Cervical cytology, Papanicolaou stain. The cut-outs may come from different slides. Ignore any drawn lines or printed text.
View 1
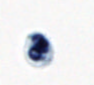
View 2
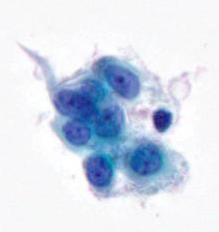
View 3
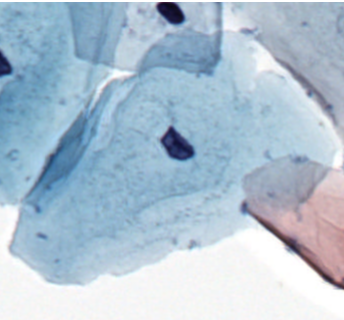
View 1: neutrophil(s)
View 2: high-grade squamous intraepithelial lesion (HSIL)
View 3: superficial squamous cell(s)